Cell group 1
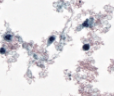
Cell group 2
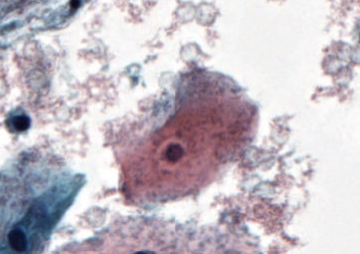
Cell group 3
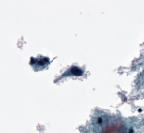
Papanicolaou-stained cervical cytology.
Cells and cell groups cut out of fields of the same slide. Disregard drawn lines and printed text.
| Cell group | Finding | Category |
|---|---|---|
| 1 | Candida spp. | organism |
| 2 | superficial squamous cell(s) | normal cellular component |
| 3 | atypical glandular cells, NOS | epithelial cell abnormality, glandular |